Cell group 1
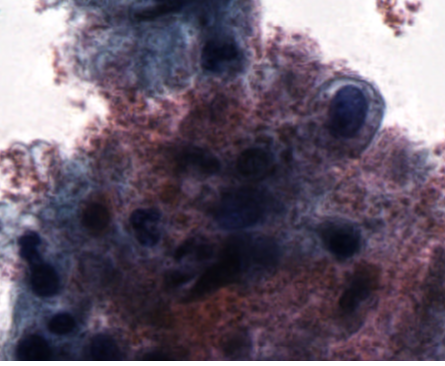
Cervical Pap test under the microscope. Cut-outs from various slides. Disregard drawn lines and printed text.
This shows squamous cell carcinoma.
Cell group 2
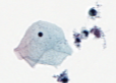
Seen here: superficial squamous cell(s) (category: normal cellular component).
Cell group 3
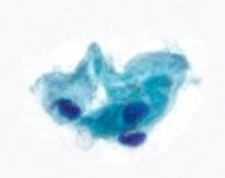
The finding here is squamous metaplasia.